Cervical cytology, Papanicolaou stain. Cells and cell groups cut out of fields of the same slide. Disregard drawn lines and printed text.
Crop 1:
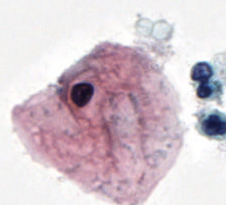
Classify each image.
Read as superficial squamous cell(s).
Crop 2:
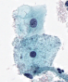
Seen here: intermediate squamous cell(s) (category: normal cellular component).
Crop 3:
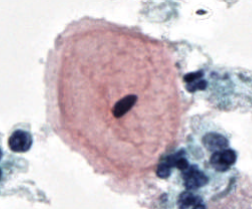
Read as superficial squamous cell(s).
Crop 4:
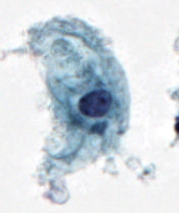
The finding here is intermediate squamous cell(s).